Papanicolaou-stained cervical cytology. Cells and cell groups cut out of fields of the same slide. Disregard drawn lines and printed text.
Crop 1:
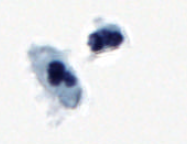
The finding here is polymorphonuclear neutrophil(s).
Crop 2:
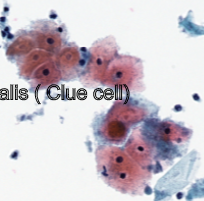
Interpretation: shift in flora suggestive of bacterial vaginosis.
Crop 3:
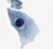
This shows intermediate squamous cell(s).
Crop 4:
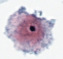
Seen here: shift in flora suggestive of bacterial vaginosis (category: organism).
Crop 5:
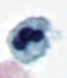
Polymorphonuclear neutrophil(s).